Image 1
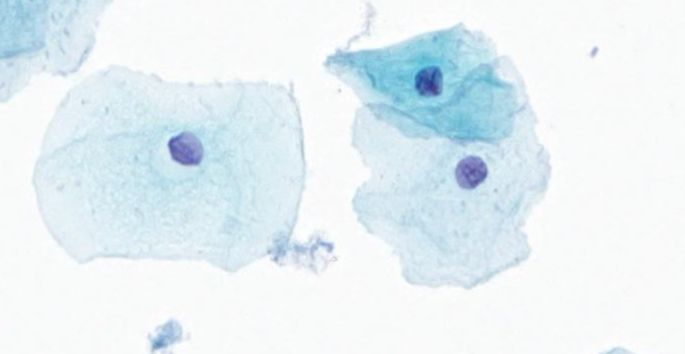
Gynecologic cytology (Pap test).
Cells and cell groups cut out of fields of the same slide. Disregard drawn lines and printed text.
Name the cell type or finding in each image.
Seen here: intermediate squamous cell(s) (category: normal cellular component).
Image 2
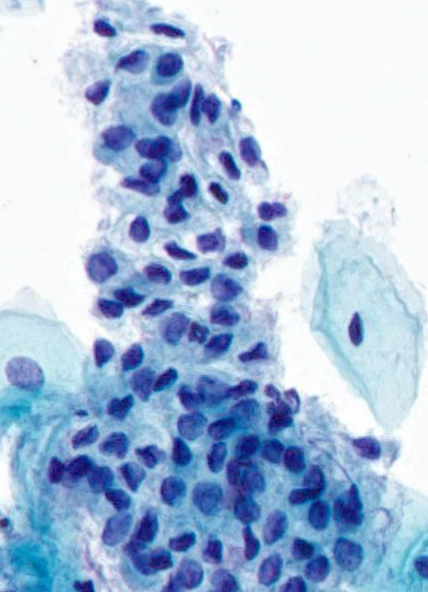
This shows endocervical glandular cell(s).
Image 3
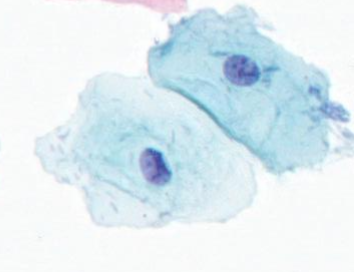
Interpretation: intermediate squamous cell(s).
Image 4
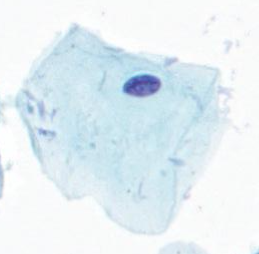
Interpretation: intermediate squamous cell(s).